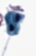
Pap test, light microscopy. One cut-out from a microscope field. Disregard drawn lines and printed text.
Interpretation: squamous metaplasia.